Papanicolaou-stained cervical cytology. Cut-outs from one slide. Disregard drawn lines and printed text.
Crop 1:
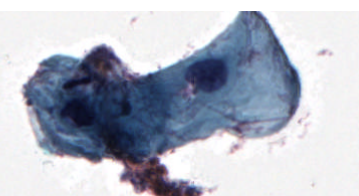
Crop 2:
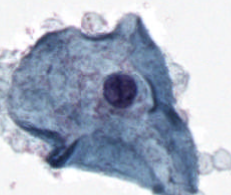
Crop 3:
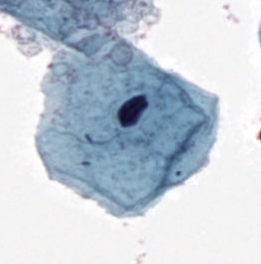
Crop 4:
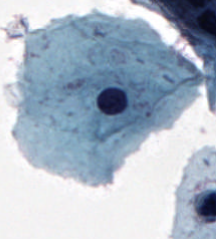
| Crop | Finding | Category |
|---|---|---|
| 1 | intermediate squamous cell(s) | normal cellular component |
| 2 | intermediate squamous cell(s) | normal cellular component |
| 3 | intermediate squamous cell(s) | normal cellular component |
| 4 | intermediate squamous cell(s) | normal cellular component |